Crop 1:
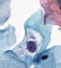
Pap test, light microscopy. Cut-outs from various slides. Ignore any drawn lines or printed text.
Finding: LSIL
Category: epithelial cell abnormality, squamous
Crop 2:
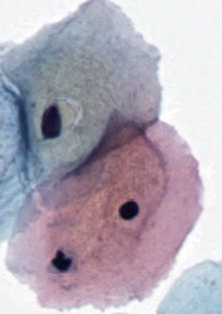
Finding: superficial squamous cell(s)
Category: normal cellular component
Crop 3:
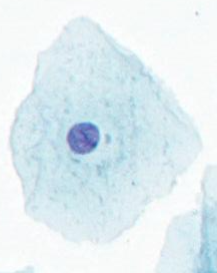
Finding: intermediate squamous cell(s)
Category: normal cellular component
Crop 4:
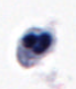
Finding: polymorphonuclear neutrophil(s)